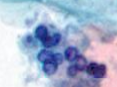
Gynecologic cytology (Pap test).
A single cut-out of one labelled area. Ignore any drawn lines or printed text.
{"finding": "neutrophil(s)"}